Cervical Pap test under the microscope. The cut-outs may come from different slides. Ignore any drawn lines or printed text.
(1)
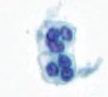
The finding here is polymorphonuclear neutrophil(s).
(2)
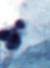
Interpretation: polymorphonuclear neutrophil(s).
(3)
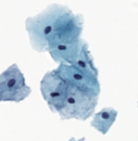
Interpretation: intermediate squamous cell(s).